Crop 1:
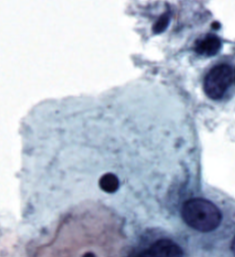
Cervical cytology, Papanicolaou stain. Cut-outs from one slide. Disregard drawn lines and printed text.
{"finding": "superficial squamous cell(s)", "category": "normal cellular component"}
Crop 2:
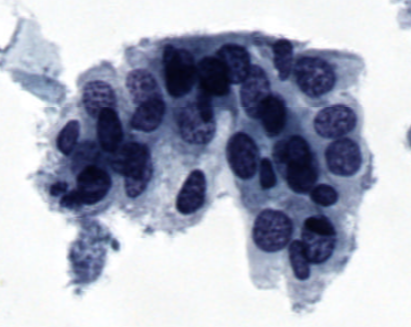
{"finding": "HSIL", "category": "epithelial cell abnormality, squamous"}
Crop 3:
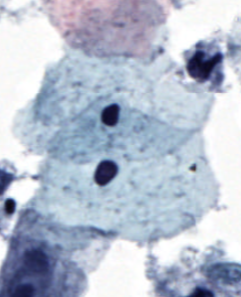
{"finding": "superficial squamous cell(s)", "category": "normal cellular component"}
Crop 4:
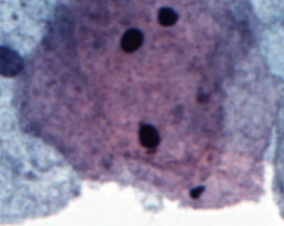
{"finding": "superficial squamous cell(s)", "category": "normal cellular component"}
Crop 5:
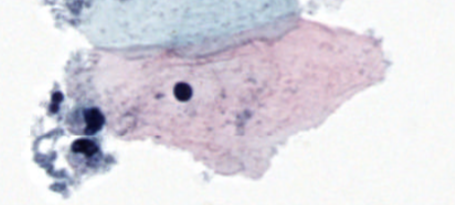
{"finding": "superficial squamous cell(s)", "category": "normal cellular component"}